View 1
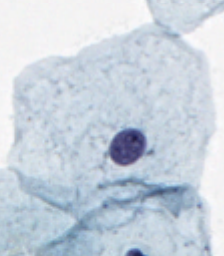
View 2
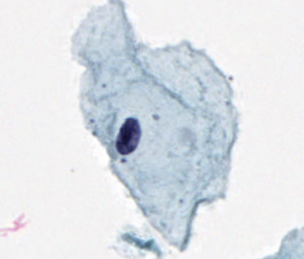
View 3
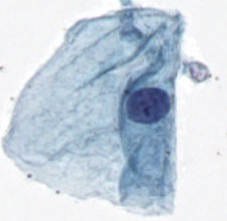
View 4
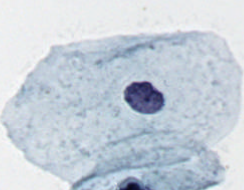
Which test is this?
Gynecologic cytology (Pap test).
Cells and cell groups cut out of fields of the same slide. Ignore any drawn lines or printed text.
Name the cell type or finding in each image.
View 1: intermediate squamous cell(s)
View 2: superficial squamous cell(s)
View 3: intermediate squamous cell(s)
View 4: intermediate squamous cell(s)